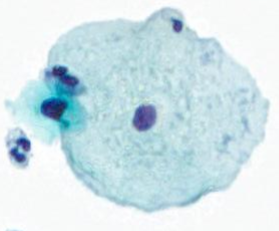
Gynecologic cytology (Pap test).
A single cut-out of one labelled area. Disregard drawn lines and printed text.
Superficial squamous cell(s). Category: normal cellular component.